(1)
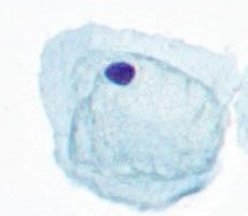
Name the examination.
Cervical Pap test under the microscope.
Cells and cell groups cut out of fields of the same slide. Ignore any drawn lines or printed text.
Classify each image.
This shows superficial squamous cell(s).
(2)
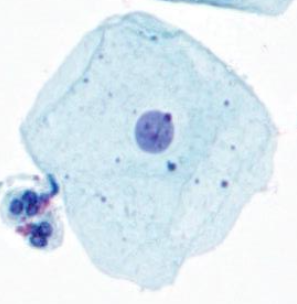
Intermediate squamous cell(s).